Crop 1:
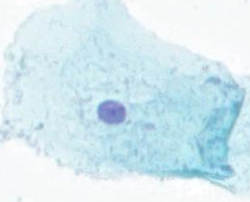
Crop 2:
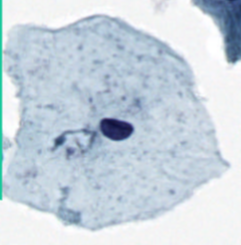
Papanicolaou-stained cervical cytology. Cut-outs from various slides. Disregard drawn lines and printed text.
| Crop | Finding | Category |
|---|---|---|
| 1 | intermediate squamous cell(s) | normal cellular component |
| 2 | superficial squamous cell(s) | normal cellular component |